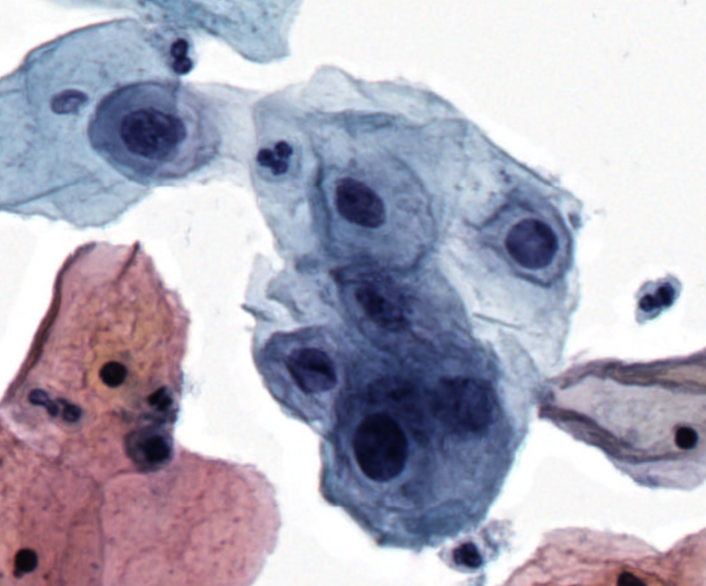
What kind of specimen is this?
Cervical cytology, Papanicolaou stain.
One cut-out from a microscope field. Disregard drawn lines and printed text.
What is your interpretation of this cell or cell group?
Read as LSIL.